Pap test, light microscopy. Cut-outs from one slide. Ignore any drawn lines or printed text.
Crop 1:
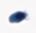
The finding here is squamous metaplasia.
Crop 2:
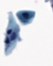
Interpretation: squamous metaplasia.